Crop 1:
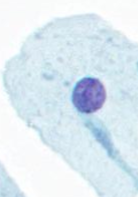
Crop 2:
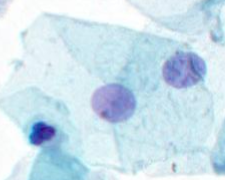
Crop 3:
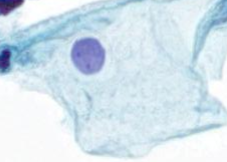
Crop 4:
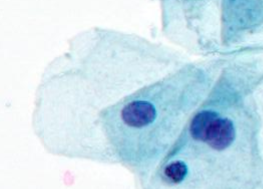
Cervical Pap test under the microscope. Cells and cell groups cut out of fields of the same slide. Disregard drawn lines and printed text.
Crop 1: intermediate squamous cell(s)
Crop 2: intermediate squamous cell(s)
Crop 3: intermediate squamous cell(s)
Crop 4: intermediate squamous cell(s)